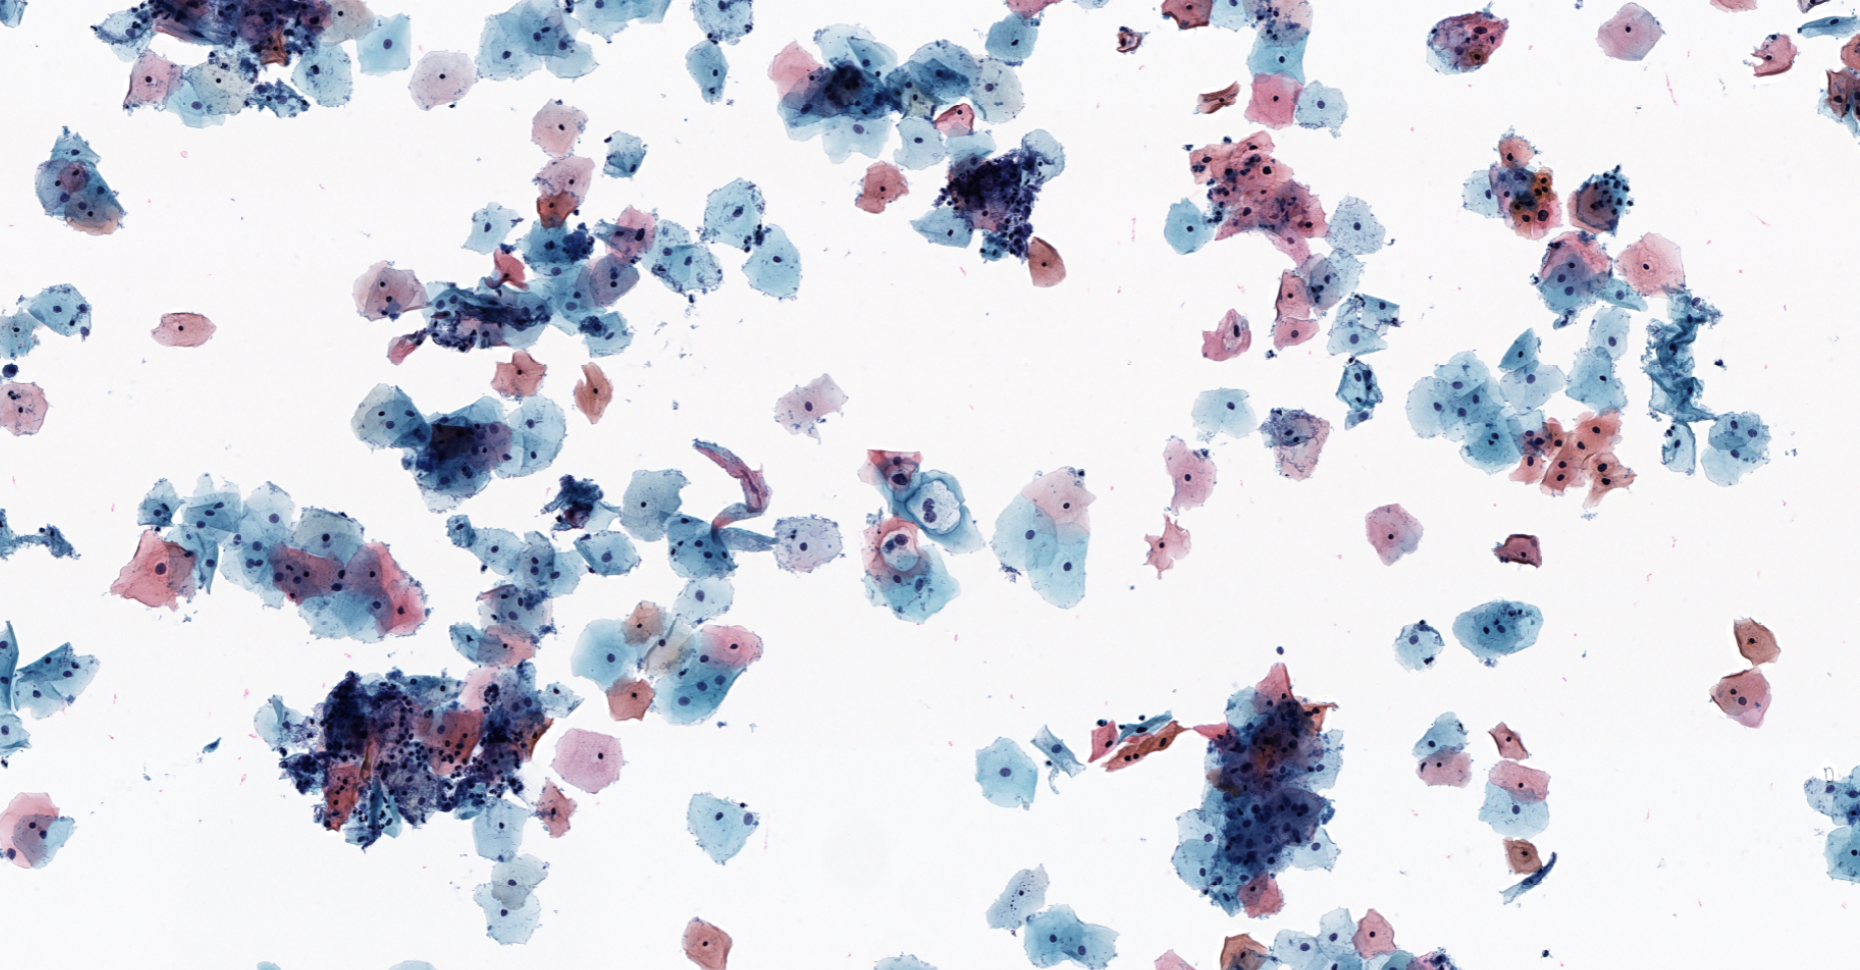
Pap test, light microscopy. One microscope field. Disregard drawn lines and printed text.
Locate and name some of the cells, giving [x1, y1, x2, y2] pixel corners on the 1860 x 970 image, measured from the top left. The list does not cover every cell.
Low-grade squamous intraepithelial lesion (LSIL) at [841, 449, 1001, 635]